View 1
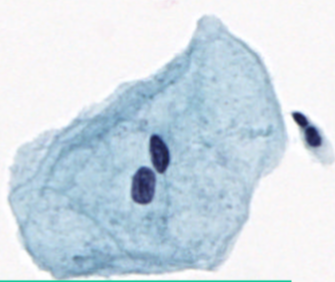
Papanicolaou-stained cervical cytology.
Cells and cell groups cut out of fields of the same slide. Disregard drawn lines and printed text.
{"finding": "intermediate squamous cell(s)", "category": "normal cellular component"}
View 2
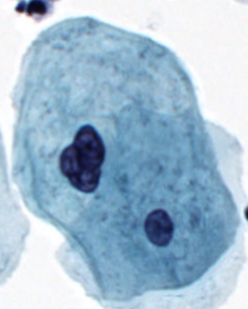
{"finding": "ASC-US", "category": "epithelial cell abnormality, squamous"}